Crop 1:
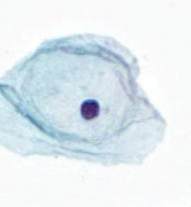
Cervical Pap test under the microscope.
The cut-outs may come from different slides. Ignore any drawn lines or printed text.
This shows superficial squamous cell(s).
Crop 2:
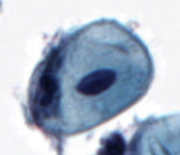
Squamous metaplasia. Category: non-neoplastic finding.
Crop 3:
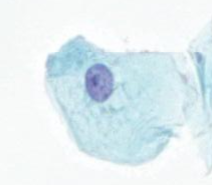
The finding here is intermediate squamous cell(s).
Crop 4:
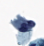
Seen here: endocervical glandular cell(s) (category: normal cellular component).
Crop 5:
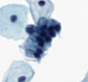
Endocervical glandular cell(s).
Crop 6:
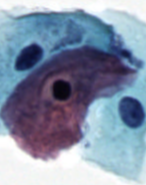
The finding here is superficial squamous cell(s).